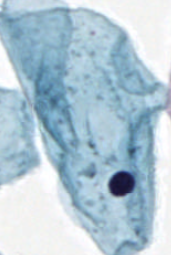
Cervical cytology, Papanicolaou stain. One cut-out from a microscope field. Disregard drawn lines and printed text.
Interpretation: intermediate squamous cell(s).